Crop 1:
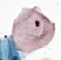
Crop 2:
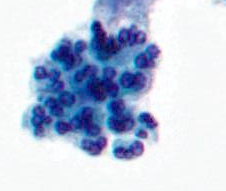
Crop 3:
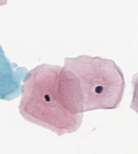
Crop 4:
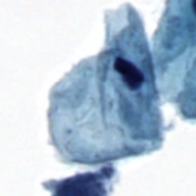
Pap test, light microscopy.
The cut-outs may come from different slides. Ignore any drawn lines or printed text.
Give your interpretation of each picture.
Crop 1: superficial squamous cell(s)
Crop 2: neutrophil(s)
Crop 3: superficial squamous cell(s)
Crop 4: superficial squamous cell(s)